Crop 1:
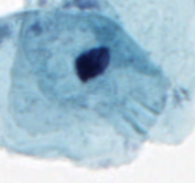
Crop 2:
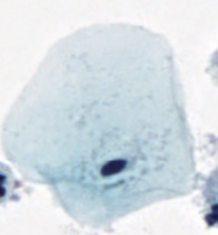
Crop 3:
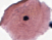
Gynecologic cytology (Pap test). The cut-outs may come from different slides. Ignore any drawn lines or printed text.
{"crop_1": "intermediate squamous cell(s)", "crop_2": "superficial squamous cell(s)", "crop_3": "superficial squamous cell(s)"}